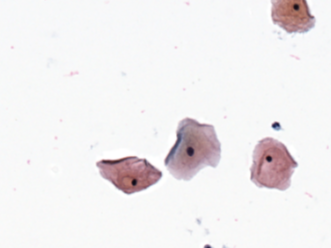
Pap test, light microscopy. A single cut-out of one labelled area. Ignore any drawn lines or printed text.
{"finding": "superficial squamous cell(s)", "category": "normal cellular component"}